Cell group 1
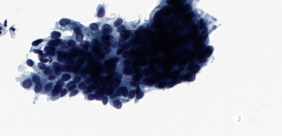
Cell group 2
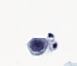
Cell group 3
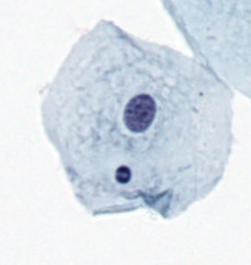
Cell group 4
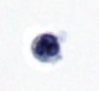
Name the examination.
Cervical Pap test under the microscope.
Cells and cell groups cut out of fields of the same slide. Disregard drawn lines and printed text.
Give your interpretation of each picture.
Cell group 1: high-grade squamous intraepithelial lesion (HSIL)
Cell group 2: high-grade squamous intraepithelial lesion (HSIL)
Cell group 3: intermediate squamous cell(s)
Cell group 4: neutrophil(s)